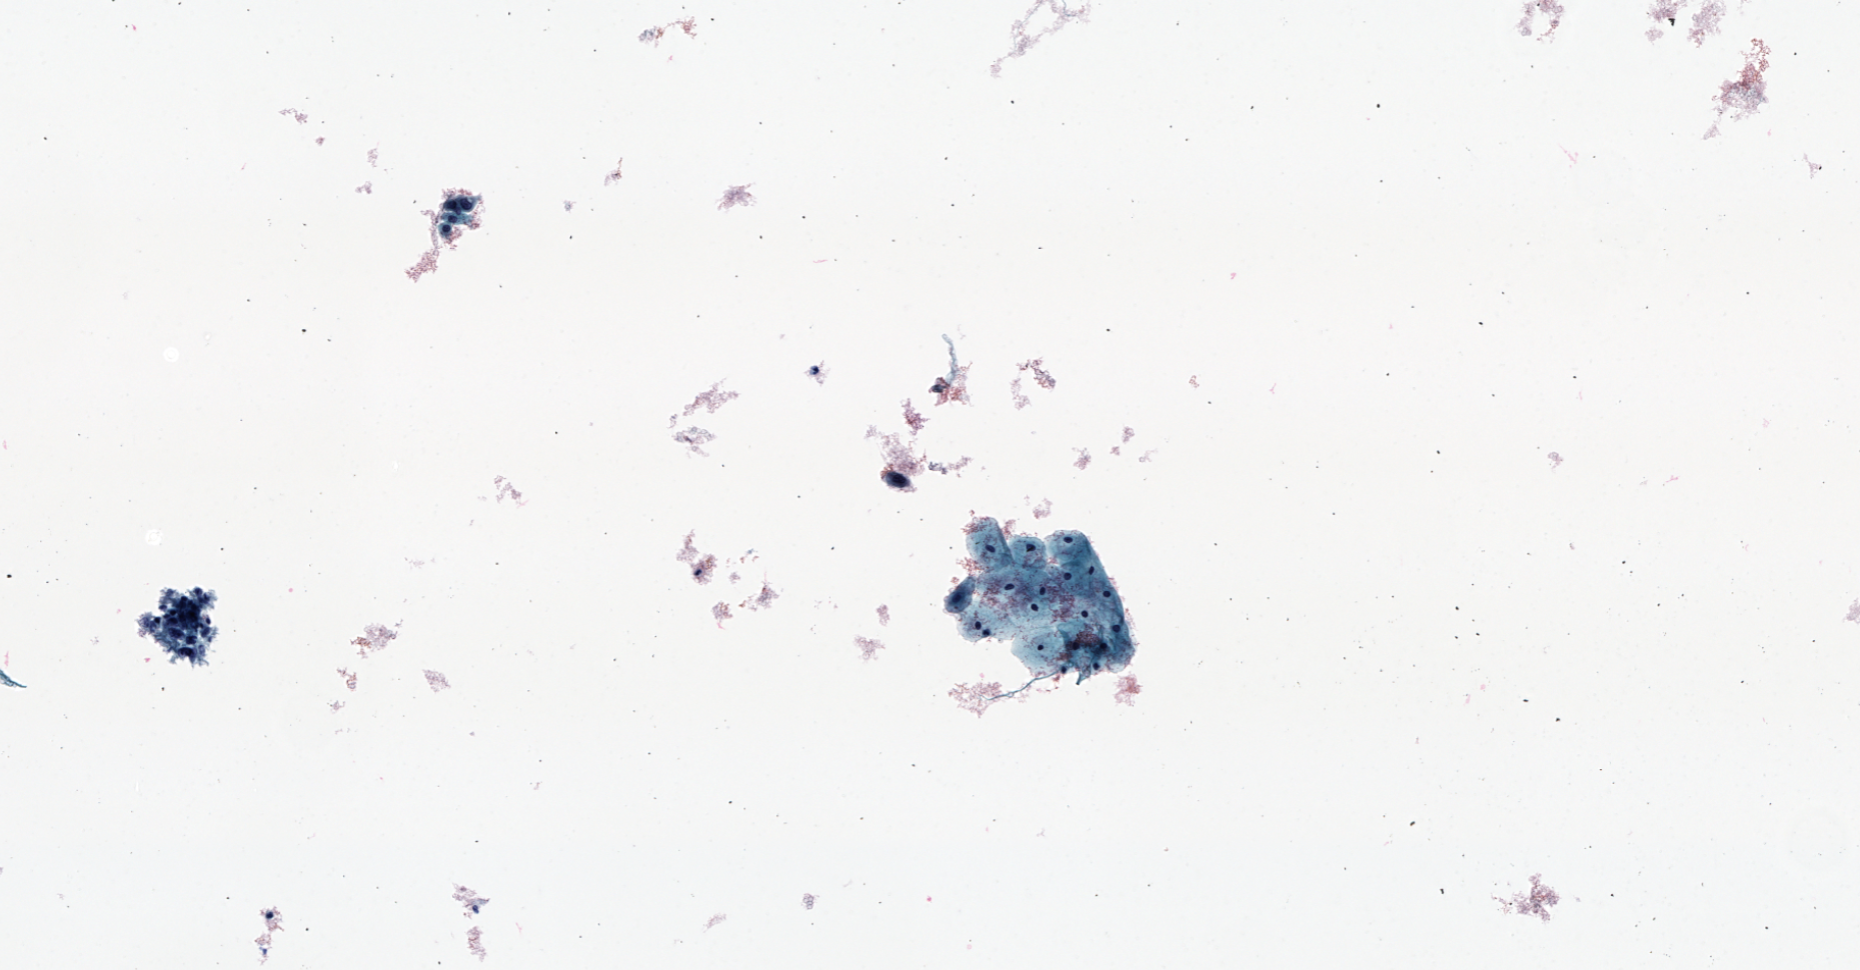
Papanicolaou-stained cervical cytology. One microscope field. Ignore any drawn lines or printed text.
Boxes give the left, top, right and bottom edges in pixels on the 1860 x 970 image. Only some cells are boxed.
ASC-H at left=108, top=561, right=267, bottom=690
ASC-H at left=403, top=176, right=518, bottom=267
Squamous metaplasia at left=925, top=567, right=998, bottom=628
Intermediate squamous cell(s) at left=1021, top=504, right=1117, bottom=573